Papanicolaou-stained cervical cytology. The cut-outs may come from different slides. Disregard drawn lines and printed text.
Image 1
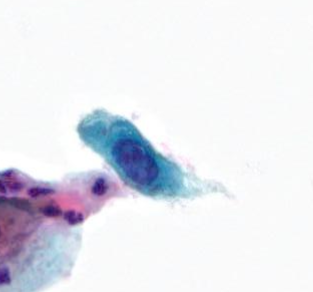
Finding: HSIL
Category: epithelial cell abnormality, squamous
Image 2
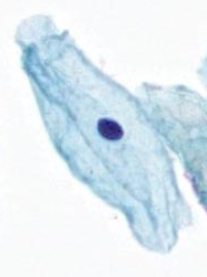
Finding: superficial squamous cell(s)
Category: normal cellular component
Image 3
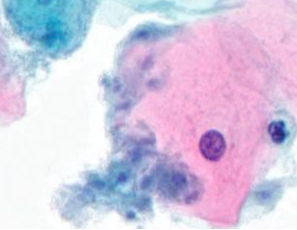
Finding: Trichomonas vaginalis
Category: organism
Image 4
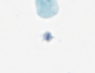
Finding: Trichomonas vaginalis
Category: organism
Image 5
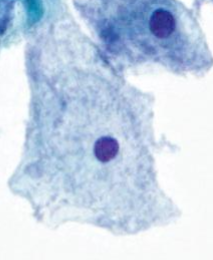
Finding: shift in flora suggestive of bacterial vaginosis
Category: organism
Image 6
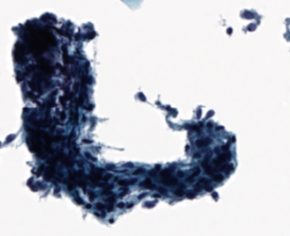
Finding: endocervical glandular cell(s)
Category: normal cellular component
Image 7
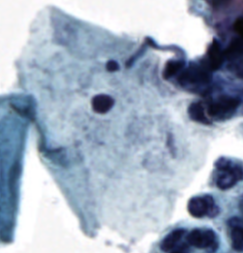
Finding: superficial squamous cell(s)
Category: normal cellular component
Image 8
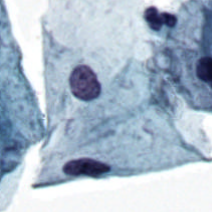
Finding: intermediate squamous cell(s)
Category: normal cellular component